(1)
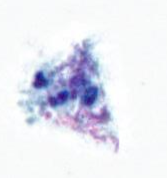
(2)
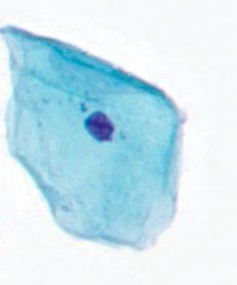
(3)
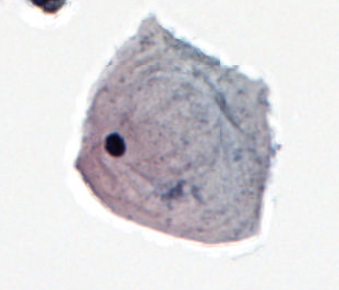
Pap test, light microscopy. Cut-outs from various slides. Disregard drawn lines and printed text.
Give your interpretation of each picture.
Image 1: neutrophil(s)
Image 2: intermediate squamous cell(s)
Image 3: superficial squamous cell(s)